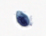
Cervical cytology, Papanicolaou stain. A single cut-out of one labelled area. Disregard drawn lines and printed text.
{"finding": "HSIL", "category": "epithelial cell abnormality, squamous"}